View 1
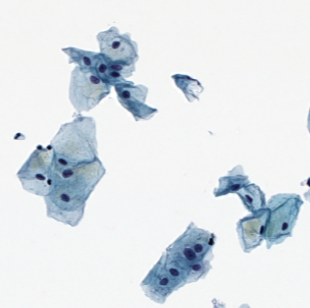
Pap test, light microscopy.
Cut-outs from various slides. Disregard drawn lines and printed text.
Seen here: intermediate squamous cell(s) (category: normal cellular component).
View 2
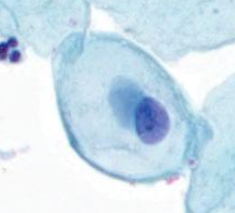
This shows parabasal cell(s).
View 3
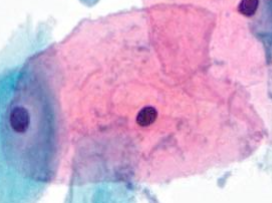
Superficial squamous cell(s). Category: normal cellular component.
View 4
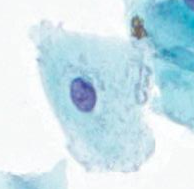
The finding here is intermediate squamous cell(s).
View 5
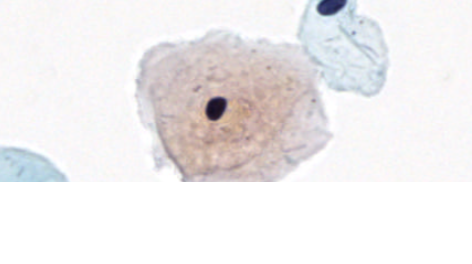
The finding here is superficial squamous cell(s).
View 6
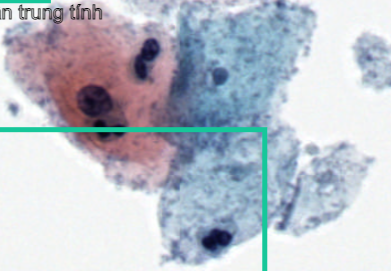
Read as Gardnerella vaginalis.
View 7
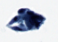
The finding here is squamous metaplasia.
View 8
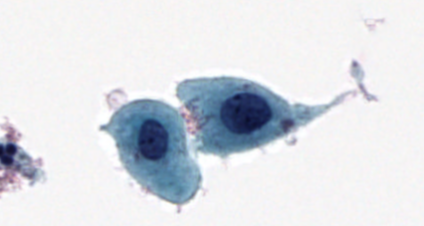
Read as squamous metaplasia.